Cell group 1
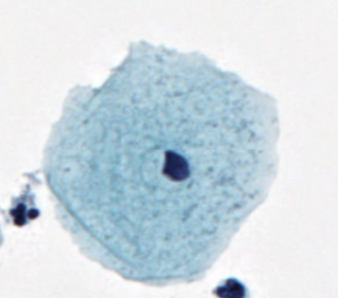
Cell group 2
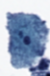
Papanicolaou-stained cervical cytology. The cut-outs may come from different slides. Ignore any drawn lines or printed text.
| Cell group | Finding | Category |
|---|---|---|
| 1 | intermediate squamous cell(s) | normal cellular component |
| 2 | Gardnerella vaginalis (shift in flora suggestive of bacterial vaginosis) | organism |